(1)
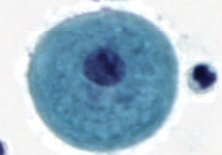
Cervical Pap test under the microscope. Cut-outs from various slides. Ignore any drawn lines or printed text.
Seen here: basal cell(s) (category: normal cellular component).
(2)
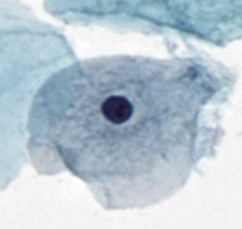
Interpretation: superficial squamous cell(s).
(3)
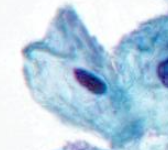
Superficial squamous cell(s).
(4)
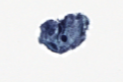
Read as shift in flora suggestive of bacterial vaginosis.
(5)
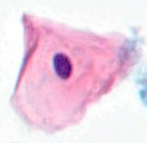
Superficial squamous cell(s).